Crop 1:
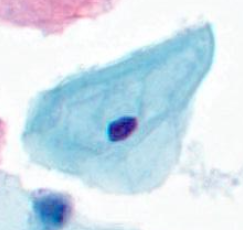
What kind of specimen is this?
Papanicolaou-stained cervical cytology.
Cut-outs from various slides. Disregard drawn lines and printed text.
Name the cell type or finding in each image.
Interpretation: intermediate squamous cell(s).
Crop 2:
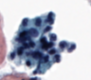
Read as endocervical cell(s).
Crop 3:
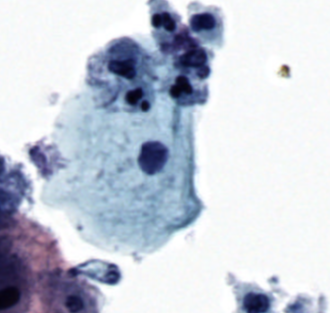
This shows intermediate squamous cell(s).
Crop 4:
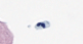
This shows polymorphonuclear neutrophil(s).
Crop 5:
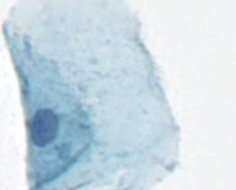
The finding here is intermediate squamous cell(s).
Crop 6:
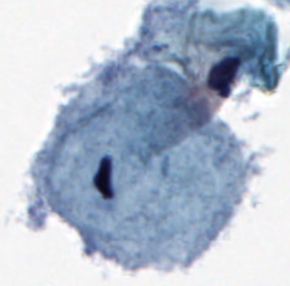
Seen here: superficial squamous cell(s) (category: normal cellular component).
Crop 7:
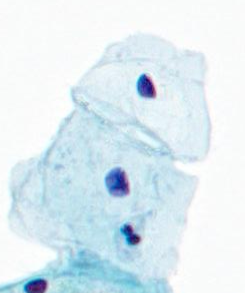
This shows intermediate squamous cell(s).
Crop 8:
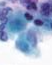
This shows Trichomonas vaginalis.